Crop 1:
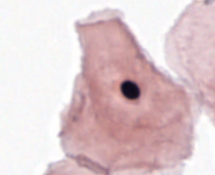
Papanicolaou-stained cervical cytology.
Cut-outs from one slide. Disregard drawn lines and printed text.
Finding: superficial squamous cell(s)
Category: normal cellular component
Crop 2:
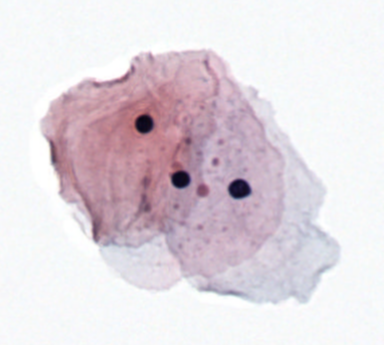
Finding: superficial squamous cell(s)
Category: normal cellular component
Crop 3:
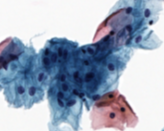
Finding: atypical squamous cells of undetermined significance (ASC-US)
Category: epithelial cell abnormality, squamous